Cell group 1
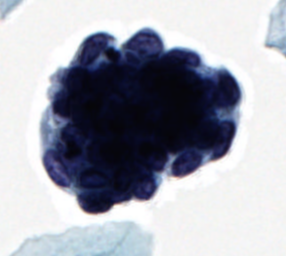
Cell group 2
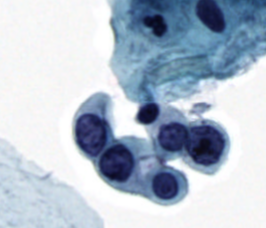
Papanicolaou-stained cervical cytology.
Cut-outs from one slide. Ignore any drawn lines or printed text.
{"cell_group_1": "endometrial cells", "cell_group_2": "HSIL"}